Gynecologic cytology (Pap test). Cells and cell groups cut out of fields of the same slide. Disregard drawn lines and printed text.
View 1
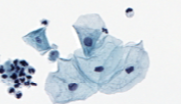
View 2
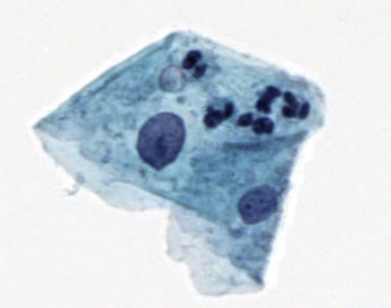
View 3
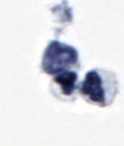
View 1: intermediate squamous cell(s)
View 2: intermediate squamous cell(s)
View 3: polymorphonuclear neutrophil(s)